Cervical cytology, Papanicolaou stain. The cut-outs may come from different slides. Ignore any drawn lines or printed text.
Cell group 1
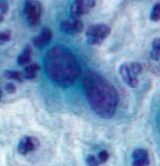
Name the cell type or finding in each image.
Read as high-grade squamous intraepithelial lesion (HSIL).
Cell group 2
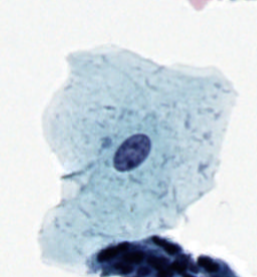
Intermediate squamous cell(s). Category: normal cellular component.
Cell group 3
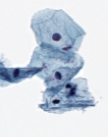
Interpretation: intermediate squamous cell(s).
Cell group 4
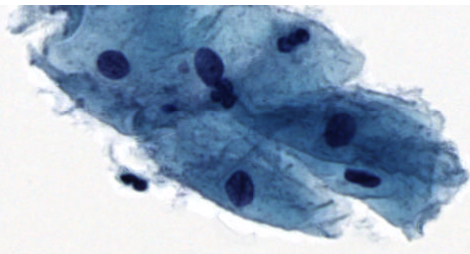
The finding here is intermediate squamous cell(s).
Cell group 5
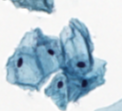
Seen here: superficial squamous cell(s) (category: normal cellular component).
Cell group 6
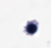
Atypical squamous cells, cannot exclude HSIL (ASC-H). Category: epithelial cell abnormality, squamous.